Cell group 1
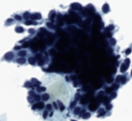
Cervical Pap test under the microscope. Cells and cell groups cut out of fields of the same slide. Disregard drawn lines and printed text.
Finding: ASC-H
Category: epithelial cell abnormality, squamous
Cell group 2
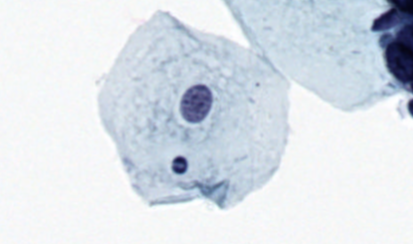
Finding: intermediate squamous cell(s)
Category: normal cellular component
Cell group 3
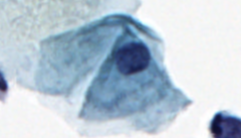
Finding: intermediate squamous cell(s)
Category: normal cellular component
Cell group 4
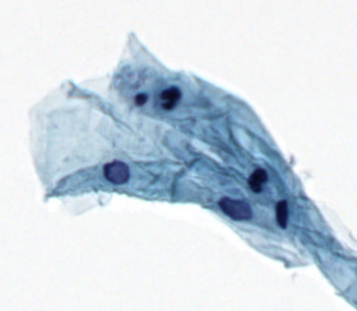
Finding: intermediate squamous cell(s)
Category: normal cellular component
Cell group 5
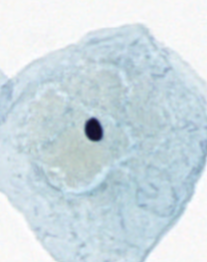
Finding: superficial squamous cell(s)
Category: normal cellular component
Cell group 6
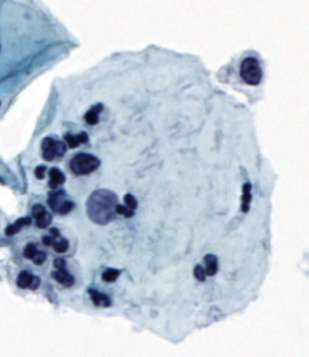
Finding: intermediate squamous cell(s)
Category: normal cellular component
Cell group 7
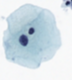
Finding: intermediate squamous cell(s)
Category: normal cellular component
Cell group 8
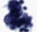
Finding: high-grade squamous intraepithelial lesion (HSIL)
Category: epithelial cell abnormality, squamous